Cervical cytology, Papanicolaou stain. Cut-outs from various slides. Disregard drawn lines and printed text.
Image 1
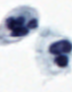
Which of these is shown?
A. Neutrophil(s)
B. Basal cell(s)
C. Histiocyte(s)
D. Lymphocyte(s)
A. Neutrophil(s)
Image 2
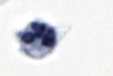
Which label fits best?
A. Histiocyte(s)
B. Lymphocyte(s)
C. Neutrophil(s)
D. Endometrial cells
C. Neutrophil(s)
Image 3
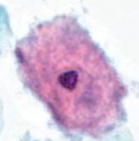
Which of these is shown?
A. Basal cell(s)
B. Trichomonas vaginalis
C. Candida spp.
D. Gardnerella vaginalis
D. Gardnerella vaginalis